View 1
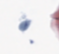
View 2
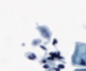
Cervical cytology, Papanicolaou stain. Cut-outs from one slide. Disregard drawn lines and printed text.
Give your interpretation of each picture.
View 1: Trichomonas vaginalis
View 2: Trichomonas vaginalis